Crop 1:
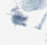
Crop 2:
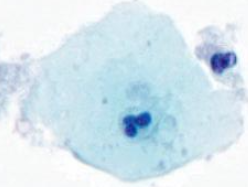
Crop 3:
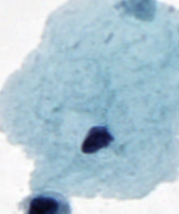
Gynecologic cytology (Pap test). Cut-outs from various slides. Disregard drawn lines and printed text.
Crop 1: Trichomonas vaginalis
Crop 2: superficial squamous cell(s)
Crop 3: superficial squamous cell(s)